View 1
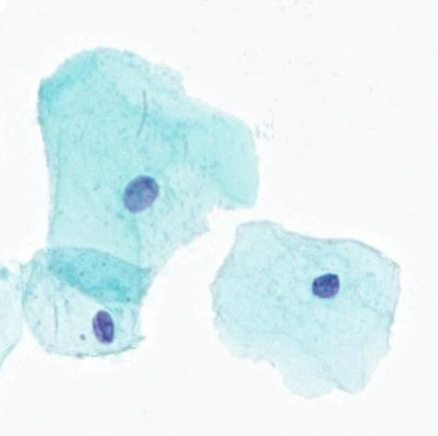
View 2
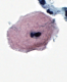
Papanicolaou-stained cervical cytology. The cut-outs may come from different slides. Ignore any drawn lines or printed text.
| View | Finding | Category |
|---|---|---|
| 1 | intermediate squamous cell(s) | normal cellular component |
| 2 | superficial squamous cell(s) | normal cellular component |